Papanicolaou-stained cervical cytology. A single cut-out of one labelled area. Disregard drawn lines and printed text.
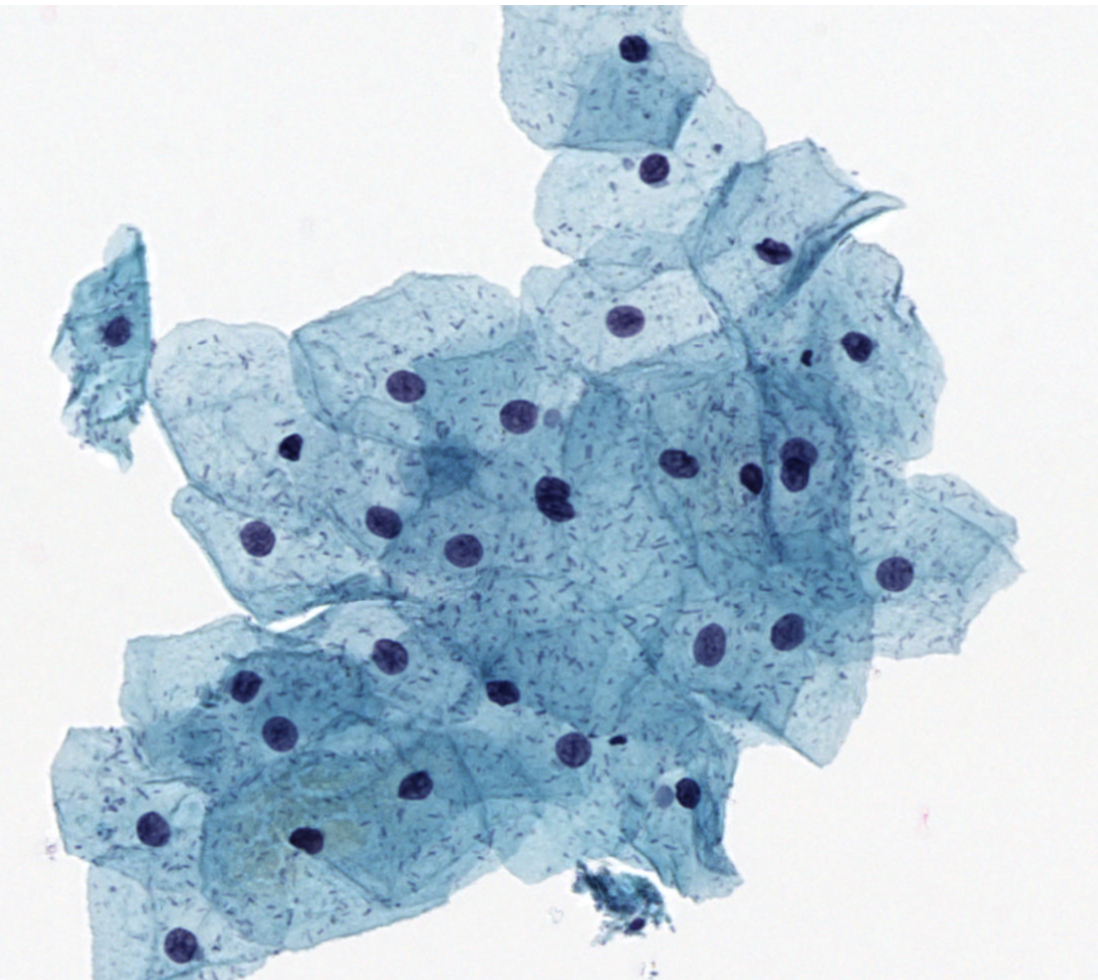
Intermediate squamous cell(s). Category: normal cellular component.